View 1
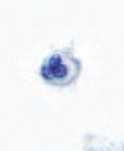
Papanicolaou-stained cervical cytology.
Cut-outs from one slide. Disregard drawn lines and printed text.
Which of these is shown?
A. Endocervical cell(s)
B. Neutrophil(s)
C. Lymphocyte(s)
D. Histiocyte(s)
B. Neutrophil(s)
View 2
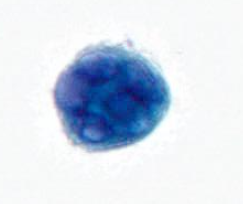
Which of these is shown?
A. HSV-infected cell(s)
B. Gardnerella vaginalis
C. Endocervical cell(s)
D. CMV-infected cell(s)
A. HSV-infected cell(s)